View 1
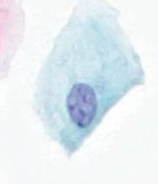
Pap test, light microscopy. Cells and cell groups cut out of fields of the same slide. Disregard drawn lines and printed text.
Finding: intermediate squamous cell(s)
Category: normal cellular component
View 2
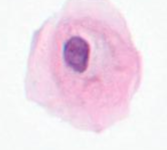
Finding: keratotic change
Category: non-neoplastic finding
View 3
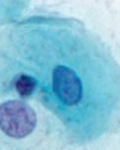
Finding: intermediate squamous cell(s)
Category: normal cellular component
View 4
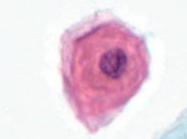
Finding: keratotic change
Category: non-neoplastic finding
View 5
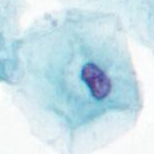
Finding: intermediate squamous cell(s)
Category: normal cellular component
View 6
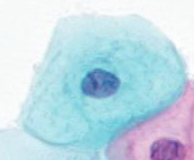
Finding: intermediate squamous cell(s)
Category: normal cellular component
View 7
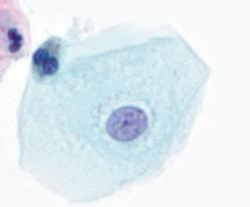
Finding: squamous cell(s) with a perinuclear halo
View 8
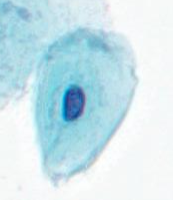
Finding: intermediate squamous cell(s)
Category: normal cellular component